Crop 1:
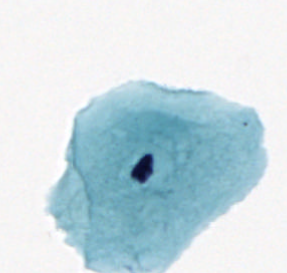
Cervical Pap test under the microscope.
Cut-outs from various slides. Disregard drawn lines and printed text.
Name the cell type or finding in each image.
Interpretation: superficial squamous cell(s).
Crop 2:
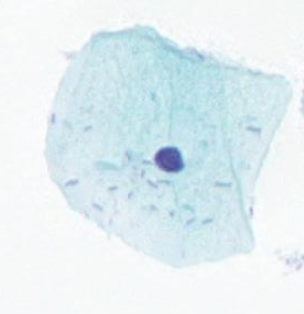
Read as superficial squamous cell(s).